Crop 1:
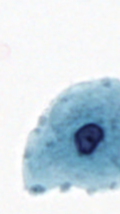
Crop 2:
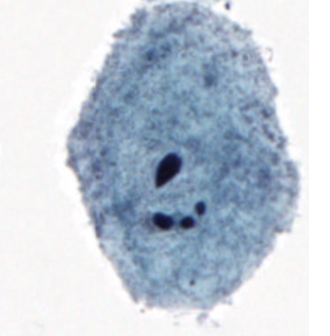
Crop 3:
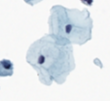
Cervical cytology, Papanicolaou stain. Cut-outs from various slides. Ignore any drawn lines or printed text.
{"crop_1": "intermediate squamous cell(s)", "crop_2": "superficial squamous cell(s)", "crop_3": "superficial squamous cell(s)"}